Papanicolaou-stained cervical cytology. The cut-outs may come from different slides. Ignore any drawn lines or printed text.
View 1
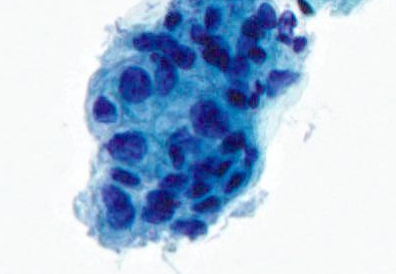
Finding: HSIL
Category: epithelial cell abnormality, squamous
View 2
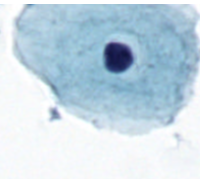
Finding: intermediate squamous cell(s)
Category: normal cellular component
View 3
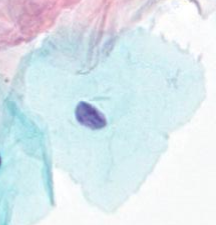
Finding: intermediate squamous cell(s)
Category: normal cellular component
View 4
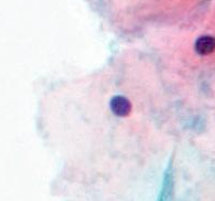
Finding: superficial squamous cell(s)
Category: normal cellular component